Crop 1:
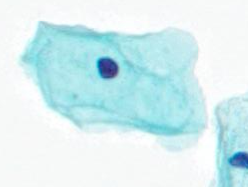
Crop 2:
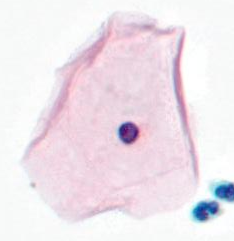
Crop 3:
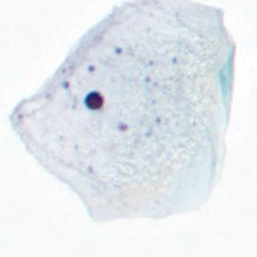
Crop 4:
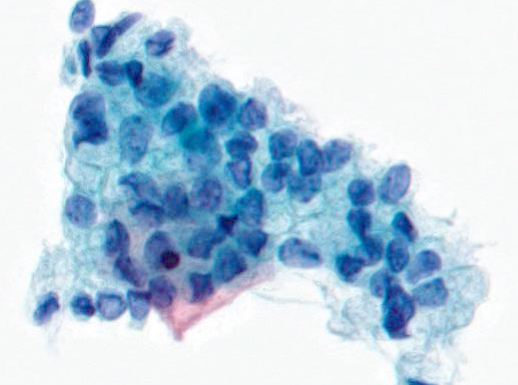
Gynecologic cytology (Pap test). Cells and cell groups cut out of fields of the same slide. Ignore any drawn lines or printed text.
Crop 1: superficial squamous cell(s)
Crop 2: superficial squamous cell(s)
Crop 3: superficial squamous cell(s)
Crop 4: endocervical cell(s)